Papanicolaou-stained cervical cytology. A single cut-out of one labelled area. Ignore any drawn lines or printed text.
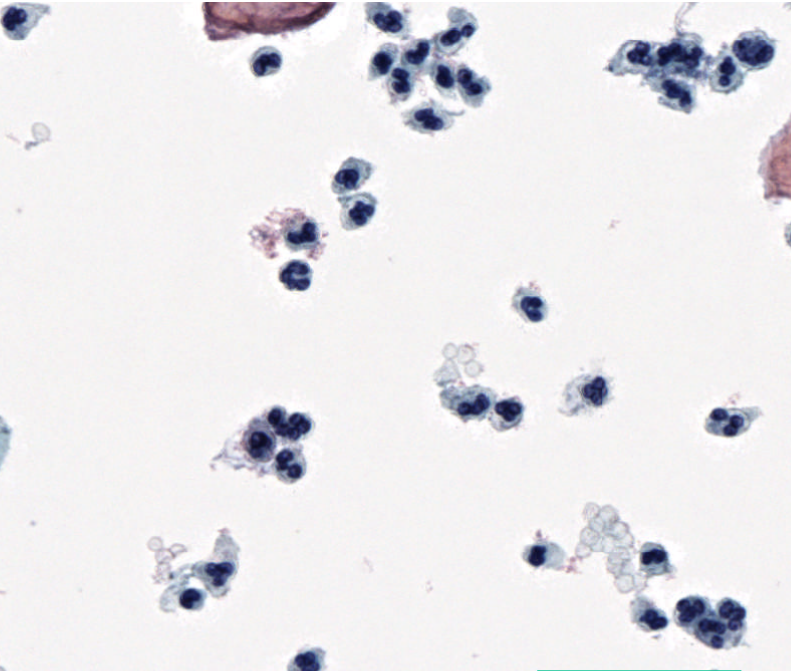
Finding: neutrophil(s)